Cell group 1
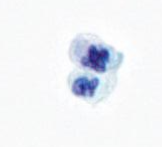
Pap test, light microscopy.
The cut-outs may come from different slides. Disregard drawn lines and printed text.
{"finding": "neutrophil(s)"}
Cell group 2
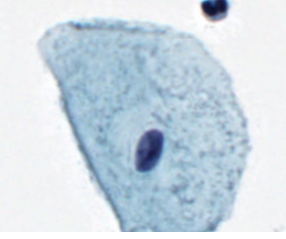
{"finding": "intermediate squamous cell(s)", "category": "normal cellular component"}
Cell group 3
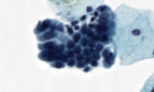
{"finding": "endocervical cell(s)", "category": "normal cellular component"}
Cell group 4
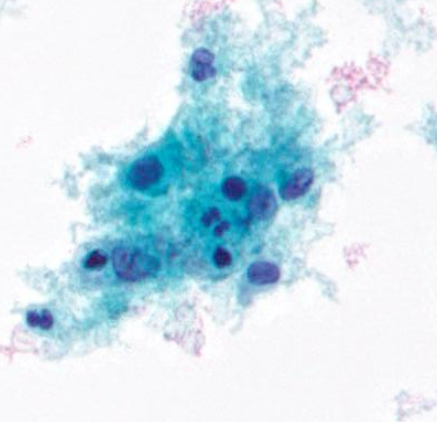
{"finding": "ASC-H", "category": "epithelial cell abnormality, squamous"}